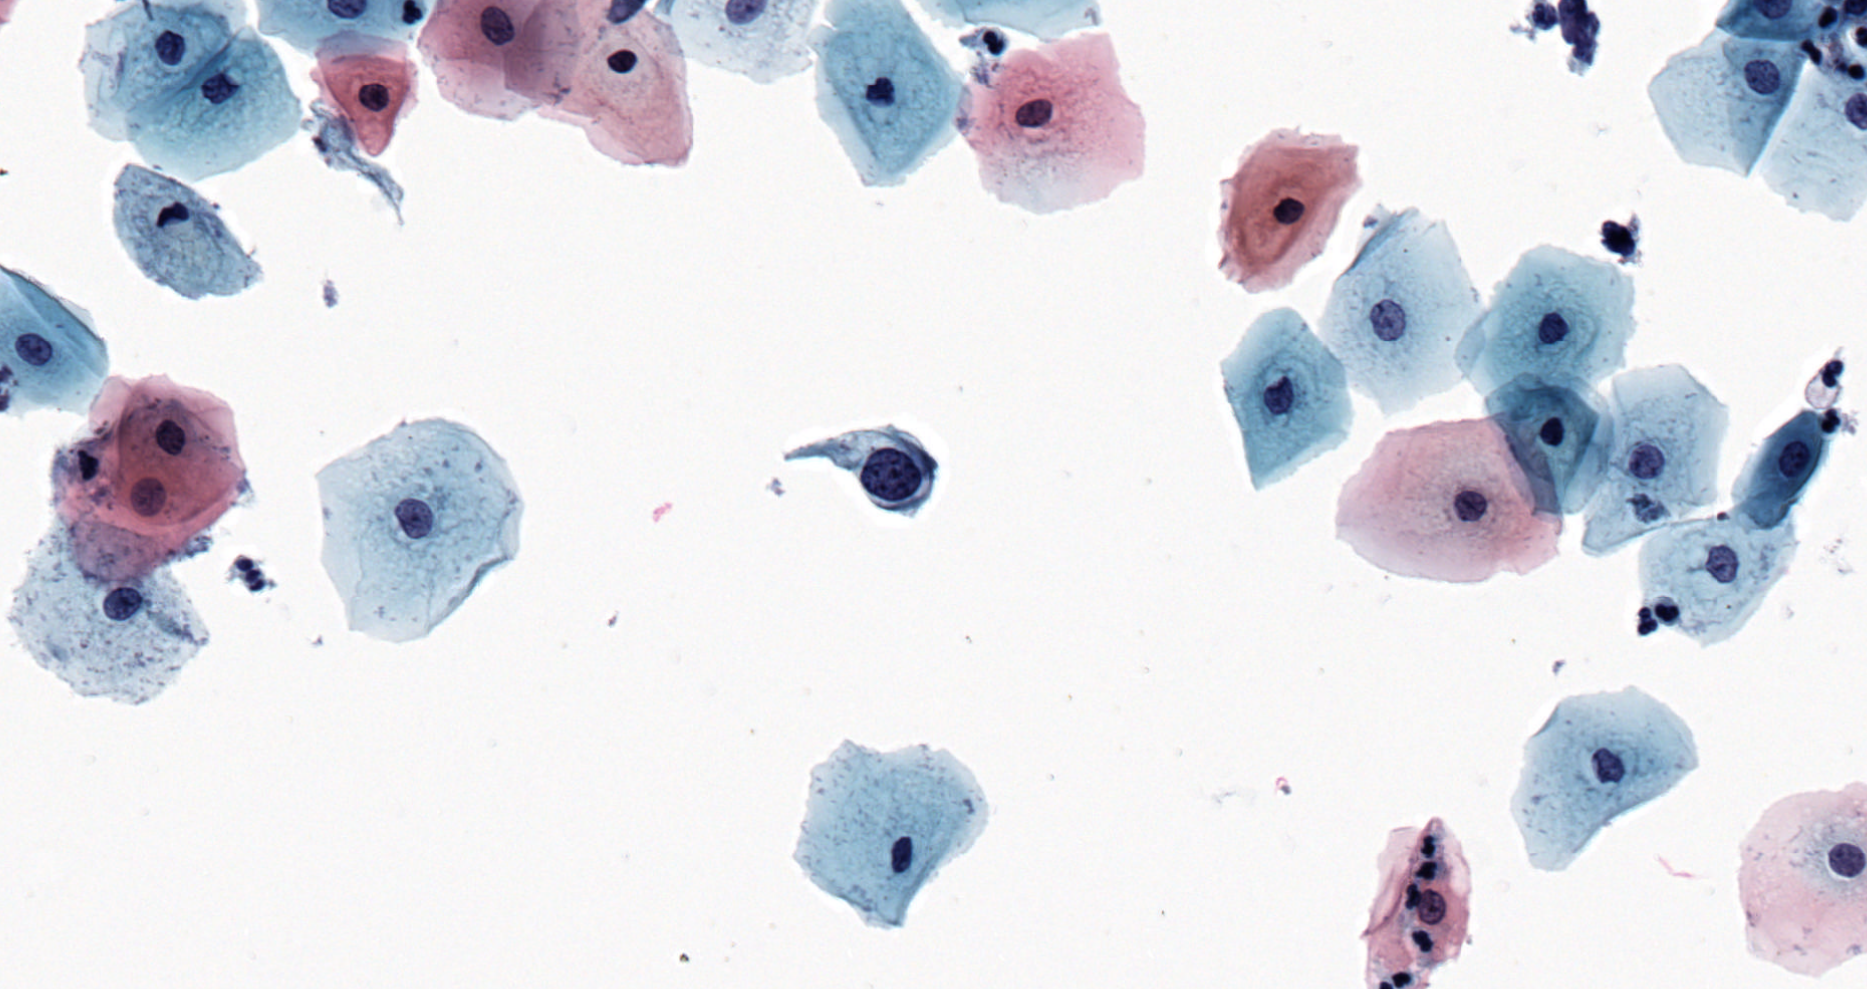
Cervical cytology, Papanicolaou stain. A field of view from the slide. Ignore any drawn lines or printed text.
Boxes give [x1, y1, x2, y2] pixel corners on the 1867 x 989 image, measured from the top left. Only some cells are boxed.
1. Superficial squamous cell(s): [301, 18, 440, 178]
2. HSIL: [752, 407, 970, 545]
3. HSIL: [765, 397, 1018, 536]
4. Superficial squamous cell(s): [774, 728, 1024, 942]
5. Superficial squamous cell(s): [1162, 104, 1391, 318]